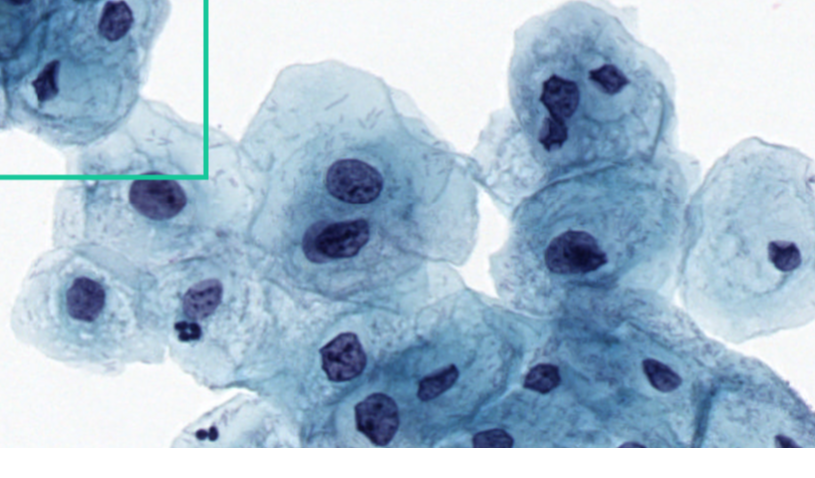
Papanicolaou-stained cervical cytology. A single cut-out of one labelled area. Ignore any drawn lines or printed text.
Finding: intermediate squamous cell(s)
Category: normal cellular component